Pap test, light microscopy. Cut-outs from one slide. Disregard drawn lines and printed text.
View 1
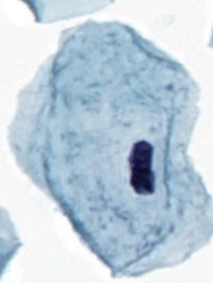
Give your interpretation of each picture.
Intermediate squamous cell(s). Category: normal cellular component.
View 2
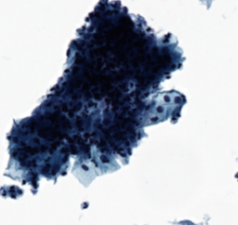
Read as polymorphonuclear neutrophil(s).
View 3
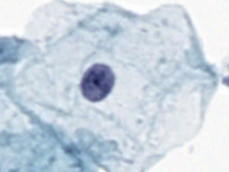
This shows intermediate squamous cell(s).
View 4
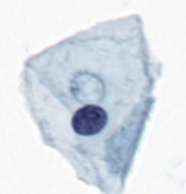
Intermediate squamous cell(s). Category: normal cellular component.
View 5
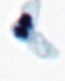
Interpretation: polymorphonuclear neutrophil(s).
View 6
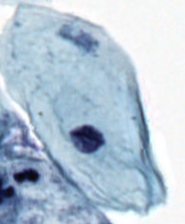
Superficial squamous cell(s). Category: normal cellular component.